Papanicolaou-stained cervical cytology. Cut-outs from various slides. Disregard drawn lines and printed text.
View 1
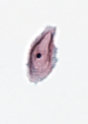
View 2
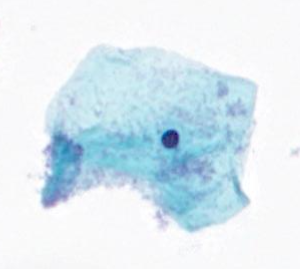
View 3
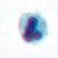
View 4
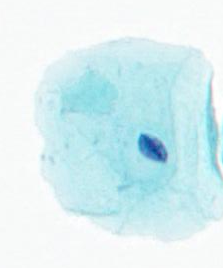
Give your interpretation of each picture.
View 1: superficial squamous cell(s)
View 2: superficial squamous cell(s)
View 3: neutrophil(s)
View 4: intermediate squamous cell(s)